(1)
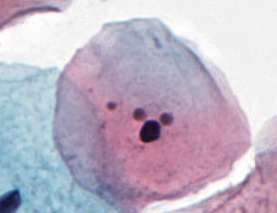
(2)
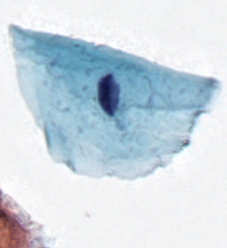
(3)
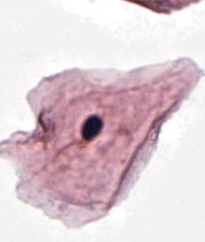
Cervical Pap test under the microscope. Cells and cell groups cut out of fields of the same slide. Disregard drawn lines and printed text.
Image 1: superficial squamous cell(s)
Image 2: intermediate squamous cell(s)
Image 3: superficial squamous cell(s)